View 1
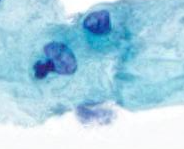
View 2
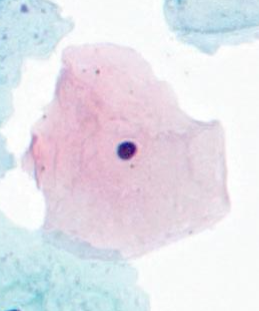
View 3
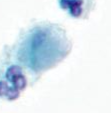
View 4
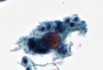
Papanicolaou-stained cervical cytology.
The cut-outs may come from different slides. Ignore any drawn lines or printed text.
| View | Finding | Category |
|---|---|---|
| 1 | intermediate squamous cell(s) | normal cellular component |
| 2 | superficial squamous cell(s) | normal cellular component |
| 3 | Trichomonas vaginalis | organism |
| 4 | HSIL | epithelial cell abnormality, squamous |